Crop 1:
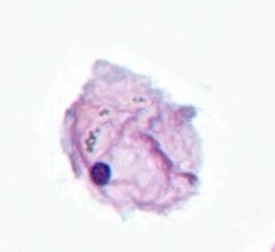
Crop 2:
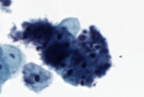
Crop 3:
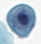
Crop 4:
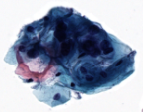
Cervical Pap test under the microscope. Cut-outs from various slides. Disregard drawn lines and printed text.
Crop 1: superficial squamous cell(s)
Crop 2: Gardnerella vaginalis
Crop 3: squamous metaplasia
Crop 4: low-grade squamous intraepithelial lesion (LSIL)